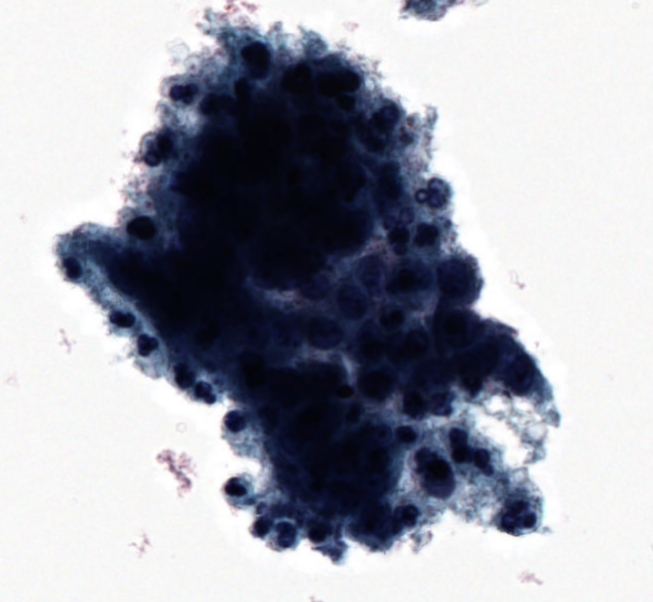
Cervical Pap test under the microscope.
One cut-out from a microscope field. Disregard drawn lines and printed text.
Seen here: atypical endometrial cells, not otherwise specified (category: epithelial cell abnormality, glandular).